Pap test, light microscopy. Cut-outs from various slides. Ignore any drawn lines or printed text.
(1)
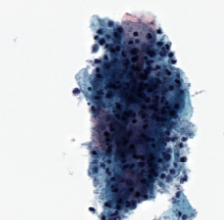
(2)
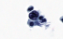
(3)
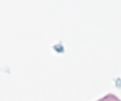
Image 1: Gardnerella vaginalis
Image 2: high-grade squamous intraepithelial lesion (HSIL)
Image 3: Trichomonas vaginalis